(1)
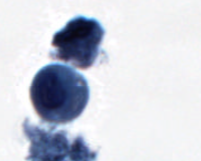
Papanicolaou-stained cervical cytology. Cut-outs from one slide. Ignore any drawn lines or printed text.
This shows basal cell(s).
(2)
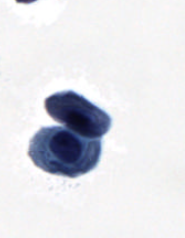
The finding here is parabasal cell(s).
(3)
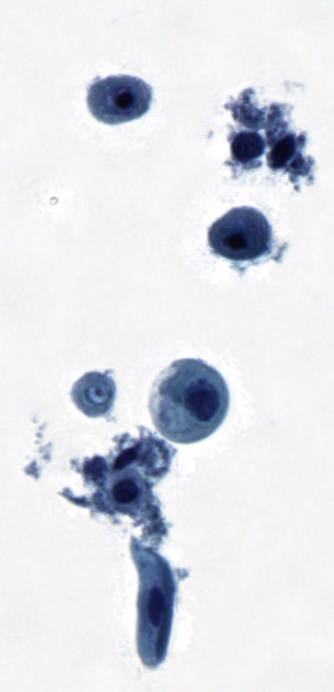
Read as parabasal cell(s).
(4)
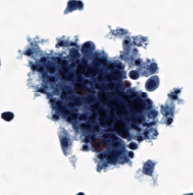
Parabasal cell(s). Category: normal cellular component.
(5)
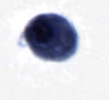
The finding here is basal cell(s).